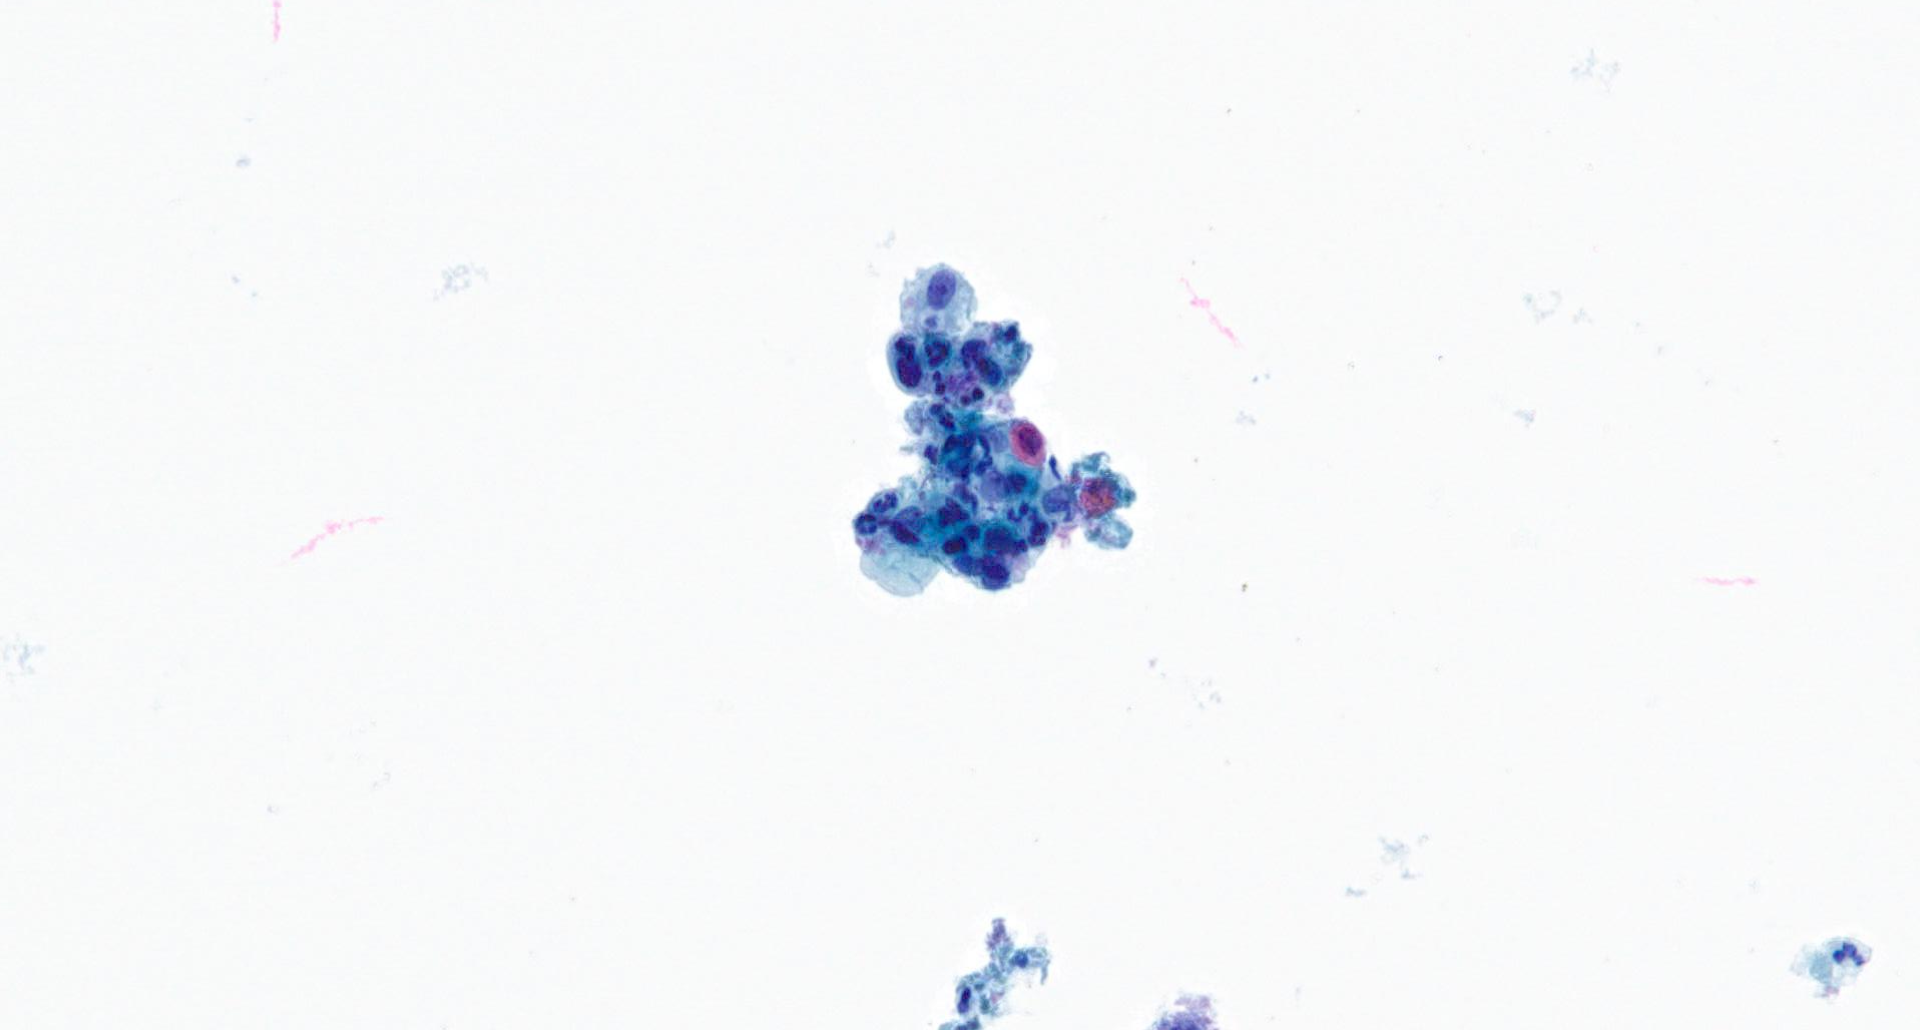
Papanicolaou-stained cervical cytology.
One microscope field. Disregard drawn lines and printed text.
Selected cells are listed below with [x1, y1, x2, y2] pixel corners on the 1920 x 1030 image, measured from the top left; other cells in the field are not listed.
- [798, 228, 1193, 653]: high-grade squamous intraepithelial lesion (HSIL)